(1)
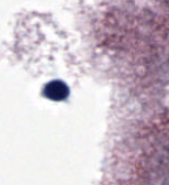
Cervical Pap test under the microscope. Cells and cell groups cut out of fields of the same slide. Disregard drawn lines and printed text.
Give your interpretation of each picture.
Read as lymphocyte(s).
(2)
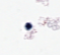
Interpretation: neutrophil(s).
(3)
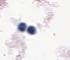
Neutrophil(s).
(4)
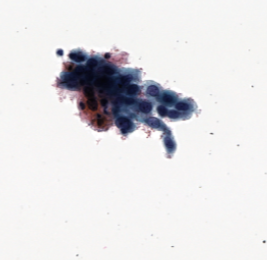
Seen here: HSIL (category: epithelial cell abnormality, squamous).
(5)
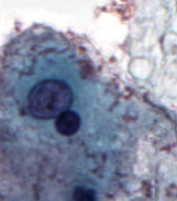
This shows intermediate squamous cell(s).
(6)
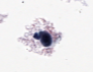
The finding here is atypical squamous cells, cannot exclude HSIL (ASC-H).
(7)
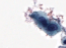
This shows atypical squamous cells, cannot exclude HSIL (ASC-H).
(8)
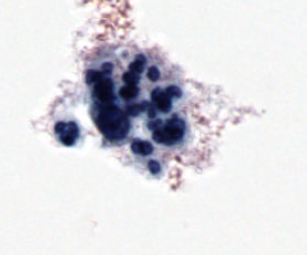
Atypical squamous cells, cannot exclude HSIL (ASC-H).